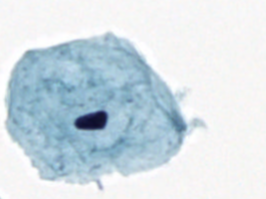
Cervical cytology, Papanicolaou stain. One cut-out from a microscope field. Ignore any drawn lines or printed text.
Interpretation: intermediate squamous cell(s).